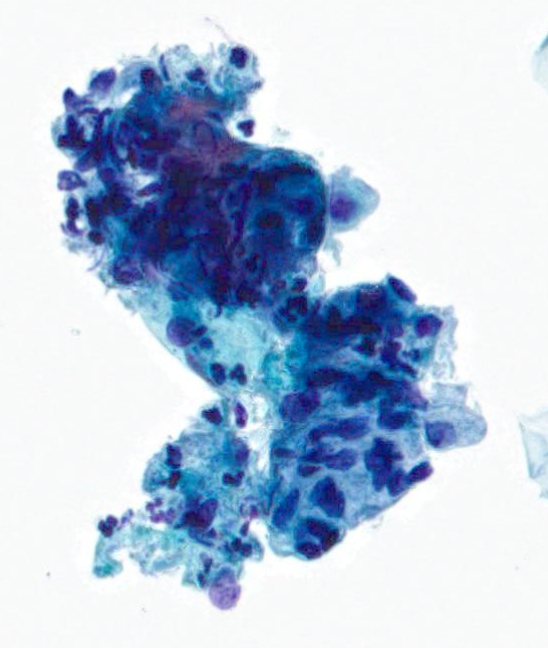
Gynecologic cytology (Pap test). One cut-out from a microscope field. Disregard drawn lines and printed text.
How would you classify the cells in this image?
LSIL. Category: epithelial cell abnormality, squamous.